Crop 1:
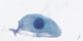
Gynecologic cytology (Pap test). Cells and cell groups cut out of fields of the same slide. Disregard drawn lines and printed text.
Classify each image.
Interpretation: intermediate squamous cell(s).
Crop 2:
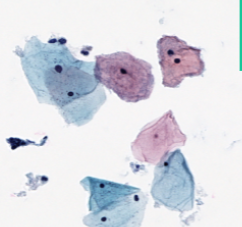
The finding here is superficial squamous cell(s).
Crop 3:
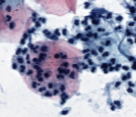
This shows neutrophil(s).
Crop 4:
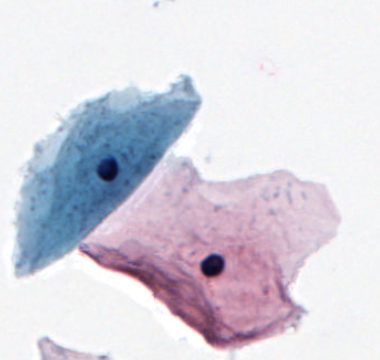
This shows superficial squamous cell(s).
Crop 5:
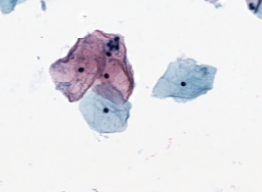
Superficial squamous cell(s). Category: normal cellular component.
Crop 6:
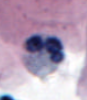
The finding here is neutrophil(s).